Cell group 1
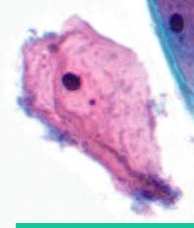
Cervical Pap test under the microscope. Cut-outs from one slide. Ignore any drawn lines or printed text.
The finding here is shift in flora suggestive of bacterial vaginosis.
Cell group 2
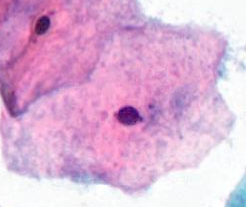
This shows shift in flora suggestive of bacterial vaginosis.
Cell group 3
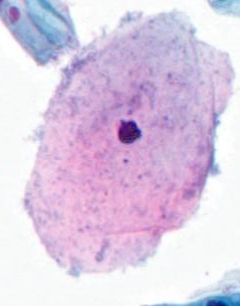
Interpretation: shift in flora suggestive of bacterial vaginosis.
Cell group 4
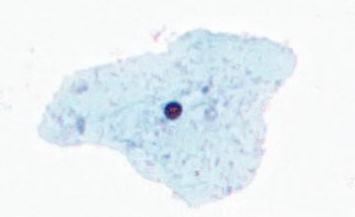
The finding here is superficial squamous cell(s).
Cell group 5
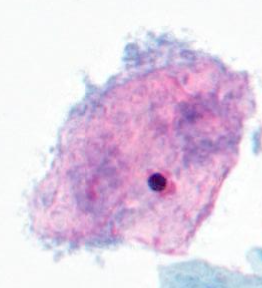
Seen here: shift in flora suggestive of bacterial vaginosis (category: organism).